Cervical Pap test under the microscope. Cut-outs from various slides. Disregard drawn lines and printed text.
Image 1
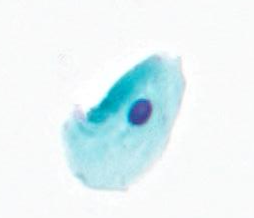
{"finding": "intermediate squamous cell(s)", "category": "normal cellular component"}
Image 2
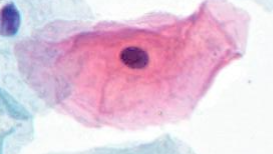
{"finding": "superficial squamous cell(s)", "category": "normal cellular component"}
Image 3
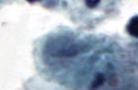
{"finding": "Trichomonas vaginalis", "category": "organism"}
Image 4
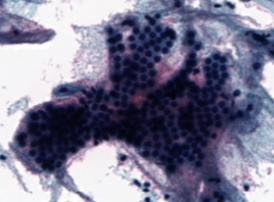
{"finding": "endocervical cell(s)", "category": "normal cellular component"}
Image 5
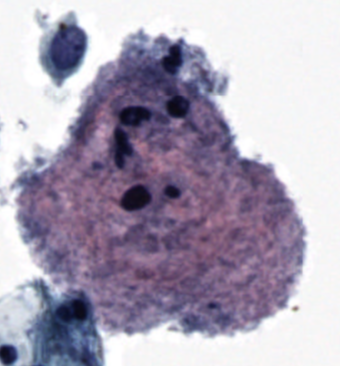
{"finding": "Gardnerella vaginalis", "category": "organism"}